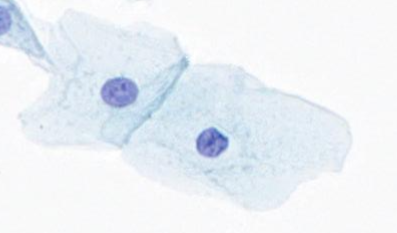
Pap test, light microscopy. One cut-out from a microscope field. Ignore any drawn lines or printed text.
Finding: intermediate squamous cell(s)
Category: normal cellular component